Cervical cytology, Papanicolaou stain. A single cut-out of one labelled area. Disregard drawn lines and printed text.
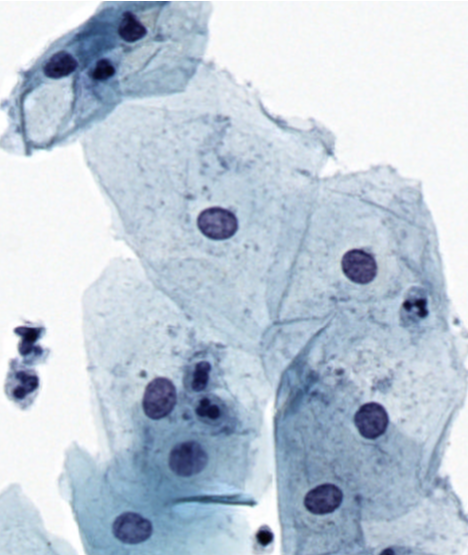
This shows intermediate squamous cell(s).